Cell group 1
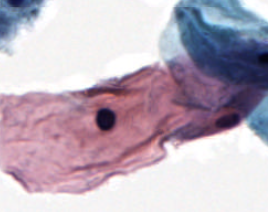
Cervical Pap test under the microscope.
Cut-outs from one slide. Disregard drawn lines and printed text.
{"finding": "superficial squamous cell(s)", "category": "normal cellular component"}
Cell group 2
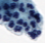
{"finding": "neutrophil(s)"}
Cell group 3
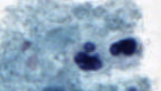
{"finding": "neutrophil(s)"}
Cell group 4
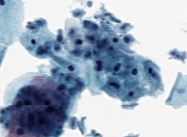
{"finding": "Gardnerella vaginalis", "category": "organism"}